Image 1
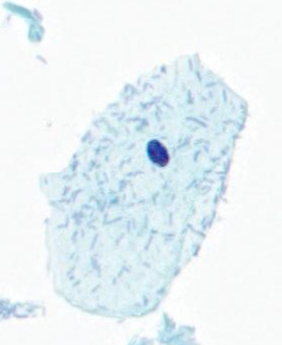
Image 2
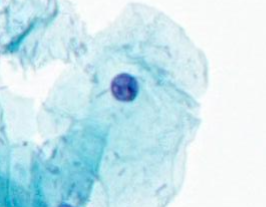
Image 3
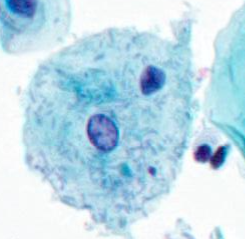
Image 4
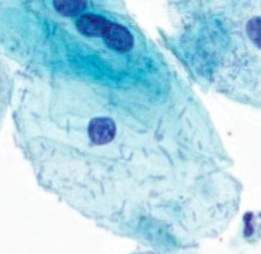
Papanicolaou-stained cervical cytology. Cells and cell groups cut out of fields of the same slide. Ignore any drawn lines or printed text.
Image 1: superficial squamous cell(s)
Image 2: superficial squamous cell(s)
Image 3: intermediate squamous cell(s)
Image 4: intermediate squamous cell(s)